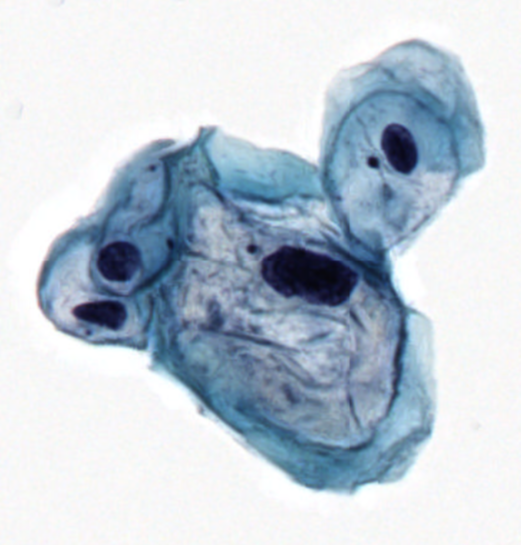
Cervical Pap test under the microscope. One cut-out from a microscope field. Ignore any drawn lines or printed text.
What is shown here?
The finding here is low-grade squamous intraepithelial lesion (LSIL).